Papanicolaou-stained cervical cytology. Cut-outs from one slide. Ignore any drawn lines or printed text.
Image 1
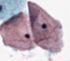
Finding: superficial squamous cell(s)
Category: normal cellular component
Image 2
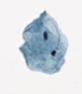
Finding: superficial squamous cell(s)
Category: normal cellular component
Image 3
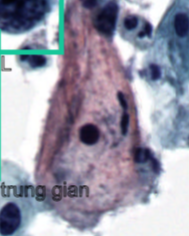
Finding: superficial squamous cell(s)
Category: normal cellular component
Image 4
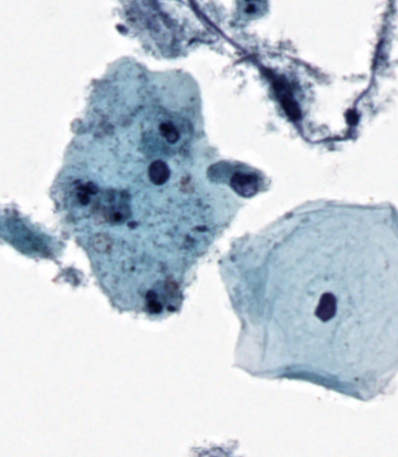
Finding: intermediate squamous cell(s)
Category: normal cellular component
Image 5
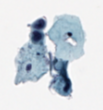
Finding: superficial squamous cell(s)
Category: normal cellular component
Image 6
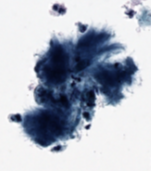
Finding: bacteria morphologically consistent with Actinomyces spp.
Category: organism